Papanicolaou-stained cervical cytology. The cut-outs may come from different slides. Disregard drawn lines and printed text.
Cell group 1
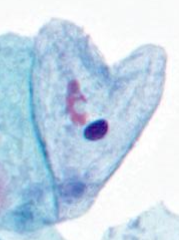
Finding: intermediate squamous cell(s)
Category: normal cellular component
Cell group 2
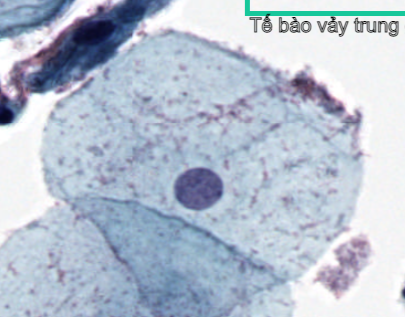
Finding: intermediate squamous cell(s)
Category: normal cellular component